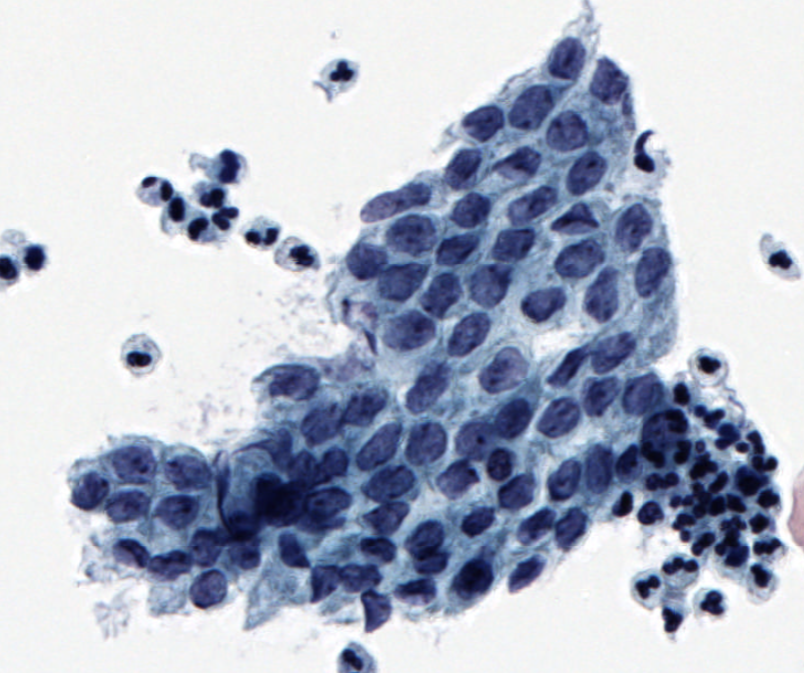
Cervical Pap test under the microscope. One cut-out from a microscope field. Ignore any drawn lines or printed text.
{"finding": "endocervical cell(s)", "category": "normal cellular component"}